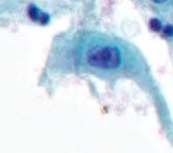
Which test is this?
Pap test, light microscopy.
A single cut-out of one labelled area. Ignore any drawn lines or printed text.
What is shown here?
This shows squamous metaplasia.